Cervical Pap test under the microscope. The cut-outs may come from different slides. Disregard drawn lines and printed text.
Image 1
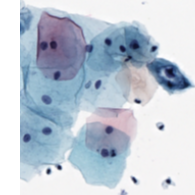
Intermediate squamous cell(s).
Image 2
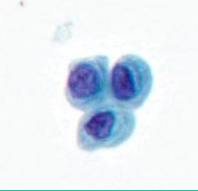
Interpretation: atypical squamous cells, cannot exclude HSIL (ASC-H).
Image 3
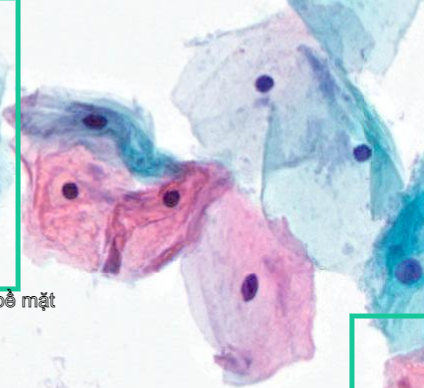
Seen here: superficial squamous cell(s) (category: normal cellular component).
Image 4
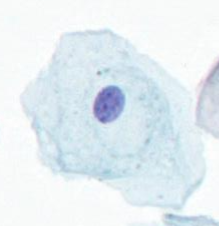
Read as intermediate squamous cell(s).
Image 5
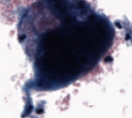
Read as cellular changes consistent with herpes simplex virus.
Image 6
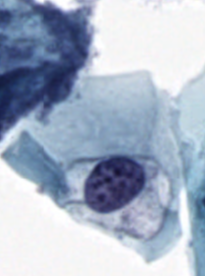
Read as LSIL.
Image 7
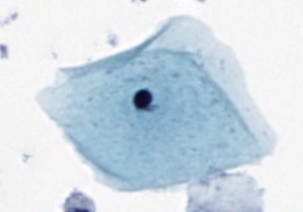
Superficial squamous cell(s). Category: normal cellular component.
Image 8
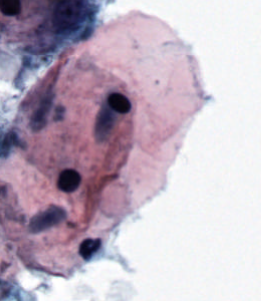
This shows superficial squamous cell(s).